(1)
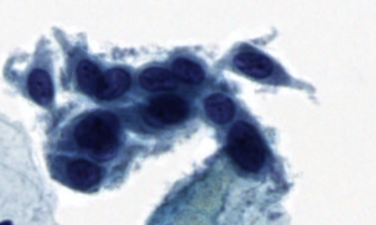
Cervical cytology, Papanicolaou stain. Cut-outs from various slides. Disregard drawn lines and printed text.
Squamous metaplasia.
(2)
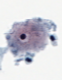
Interpretation: shift in flora suggestive of bacterial vaginosis.
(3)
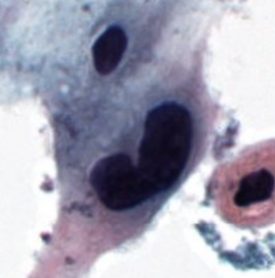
Seen here: squamous cell carcinoma (category: epithelial cell abnormality, squamous).
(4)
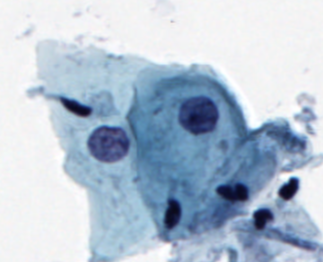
Seen here: intermediate squamous cell(s) (category: normal cellular component).